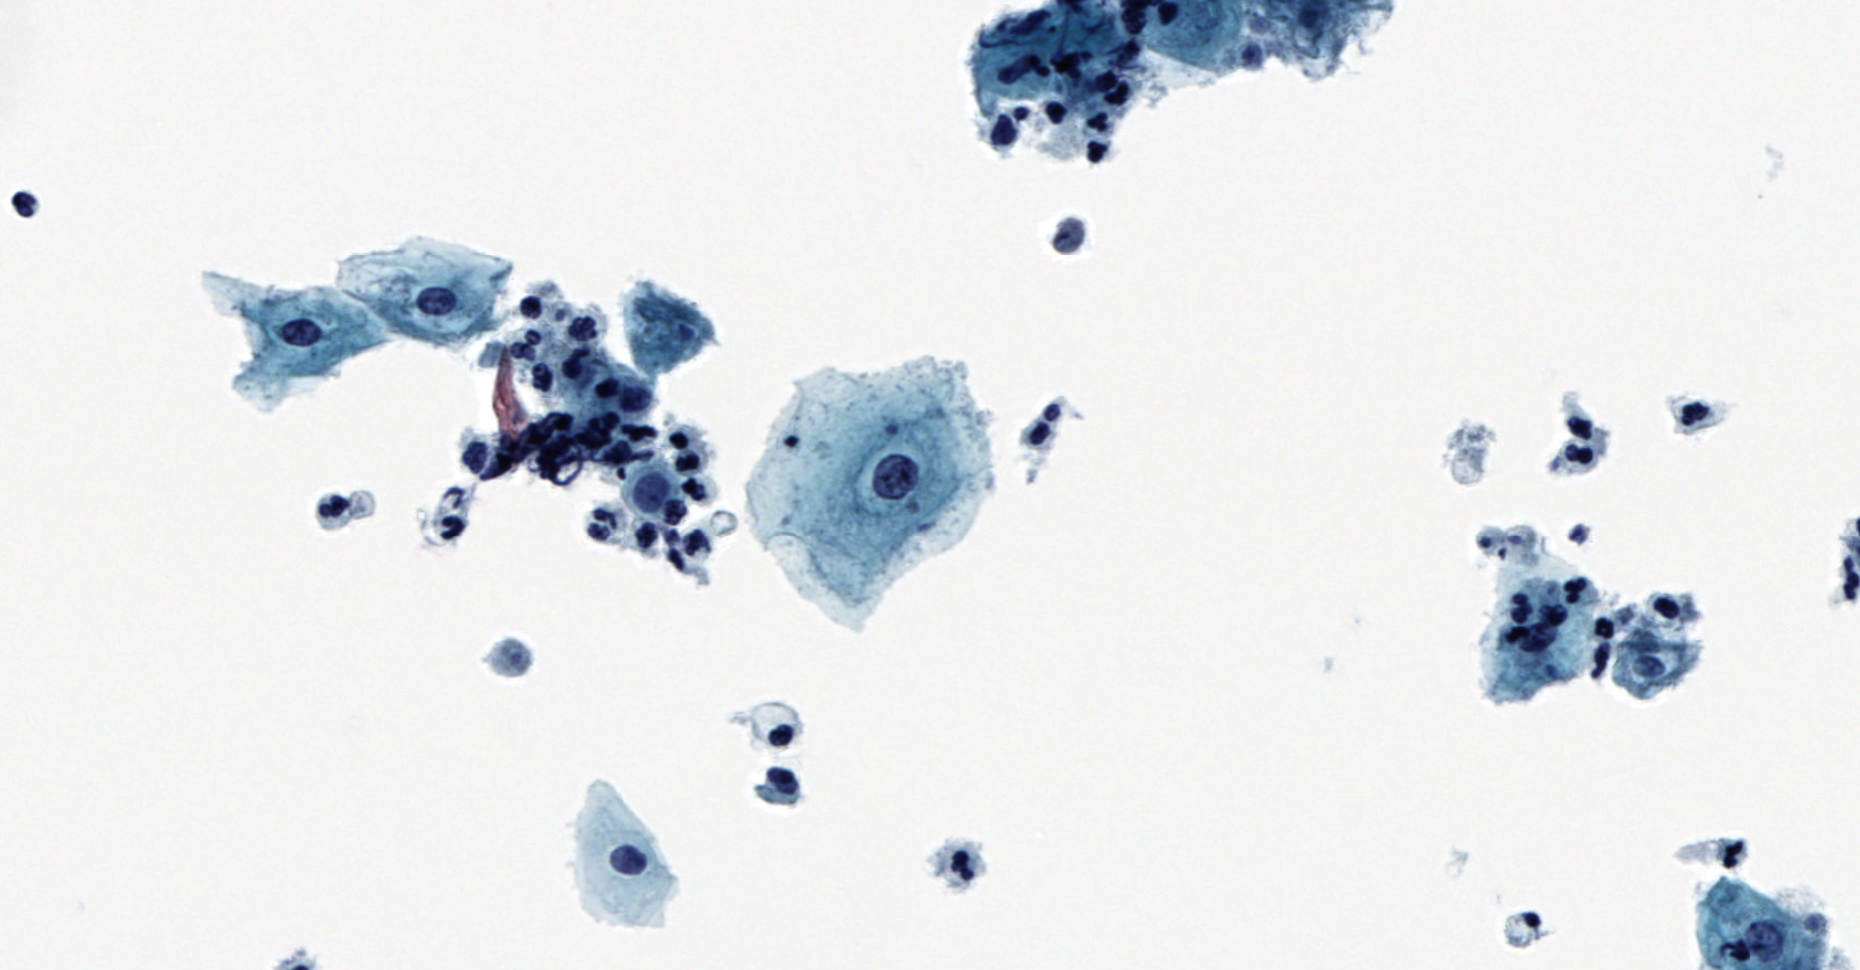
Pap test, light microscopy.
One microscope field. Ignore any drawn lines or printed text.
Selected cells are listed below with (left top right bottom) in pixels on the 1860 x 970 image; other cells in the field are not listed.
Intermediate squamous cell(s) at (146 189 592 416)
Trichomonas vaginalis at (471 615 576 683)
Intermediate squamous cell(s) at (476 748 824 970)
Intermediate squamous cell(s) at (758 307 1038 635)
Trichomonas vaginalis at (1026 198 1139 289)
Intermediate squamous cell(s) at (1587 597 1746 712)